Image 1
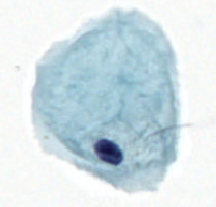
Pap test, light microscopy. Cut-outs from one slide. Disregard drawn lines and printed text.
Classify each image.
Seen here: intermediate squamous cell(s) (category: normal cellular component).
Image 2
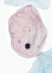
Read as superficial squamous cell(s).
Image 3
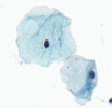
Superficial squamous cell(s). Category: normal cellular component.